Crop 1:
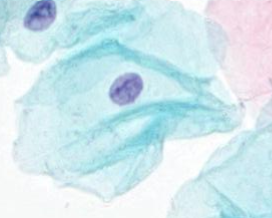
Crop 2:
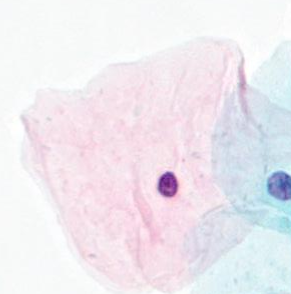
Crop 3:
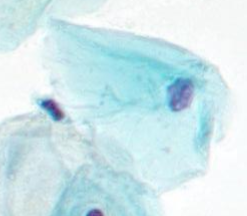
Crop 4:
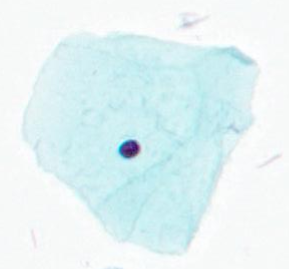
Gynecologic cytology (Pap test).
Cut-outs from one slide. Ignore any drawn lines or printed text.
{"crop_1": "intermediate squamous cell(s)", "crop_2": "superficial squamous cell(s)", "crop_3": "intermediate squamous cell(s)", "crop_4": "superficial squamous cell(s)"}